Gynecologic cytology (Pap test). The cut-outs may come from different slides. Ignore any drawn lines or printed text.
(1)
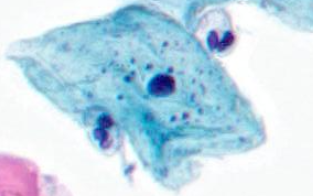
Seen here: keratotic change (category: non-neoplastic finding).
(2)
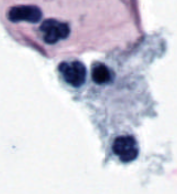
The finding here is polymorphonuclear neutrophil(s).
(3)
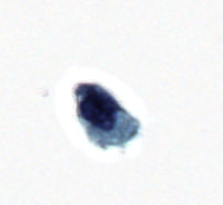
This shows parabasal cell(s).
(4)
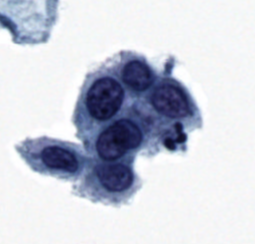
This shows squamous metaplasia.
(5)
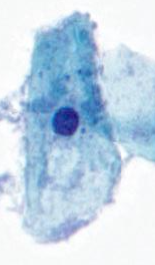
The finding here is Gardnerella vaginalis.